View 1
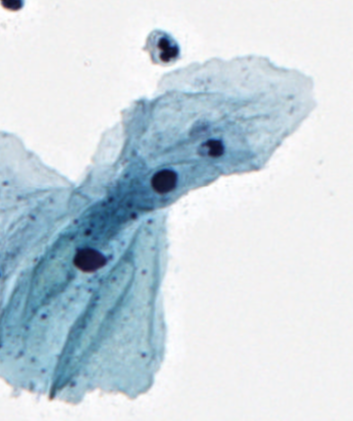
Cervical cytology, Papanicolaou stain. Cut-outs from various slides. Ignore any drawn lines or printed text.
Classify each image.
The finding here is superficial squamous cell(s).
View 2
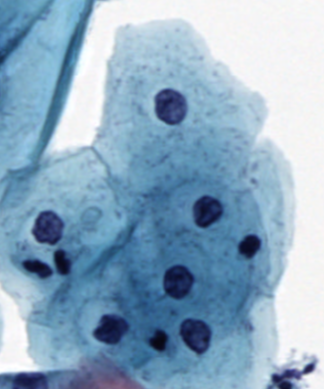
Seen here: intermediate squamous cell(s) (category: normal cellular component).
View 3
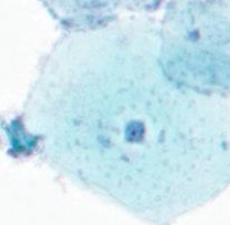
Interpretation: superficial squamous cell(s).
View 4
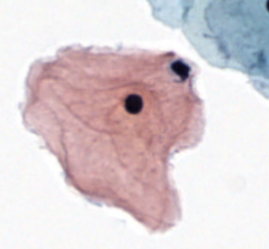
Superficial squamous cell(s). Category: normal cellular component.
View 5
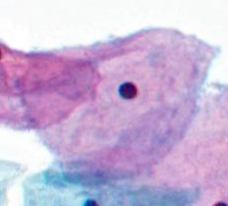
This shows superficial squamous cell(s).
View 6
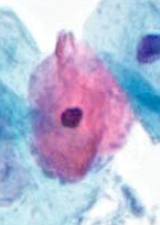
Seen here: superficial squamous cell(s) (category: normal cellular component).
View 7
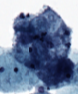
This shows Gardnerella vaginalis.
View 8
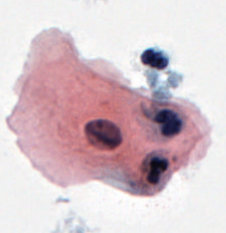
The finding here is superficial squamous cell(s).